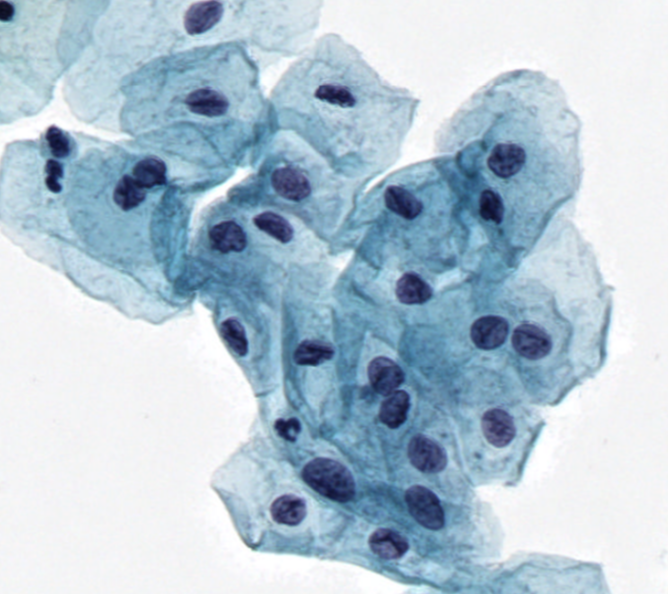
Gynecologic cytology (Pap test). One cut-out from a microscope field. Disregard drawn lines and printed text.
The finding here is intermediate squamous cell(s).